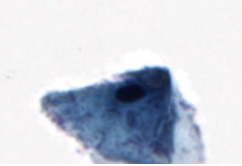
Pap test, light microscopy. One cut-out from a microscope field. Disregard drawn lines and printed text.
Superficial squamous cell(s).